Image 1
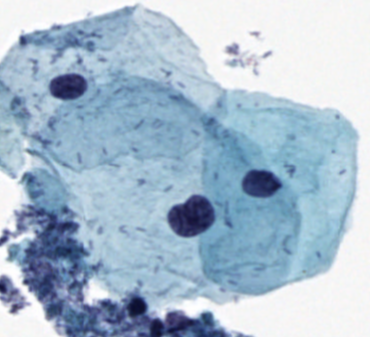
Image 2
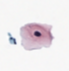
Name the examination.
Papanicolaou-stained cervical cytology.
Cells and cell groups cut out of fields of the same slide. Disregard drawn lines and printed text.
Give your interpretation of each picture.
Image 1: intermediate squamous cell(s)
Image 2: superficial squamous cell(s)